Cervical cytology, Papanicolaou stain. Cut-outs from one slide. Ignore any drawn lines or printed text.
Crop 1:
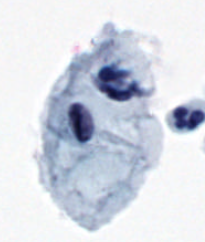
Finding: intermediate squamous cell(s)
Category: normal cellular component
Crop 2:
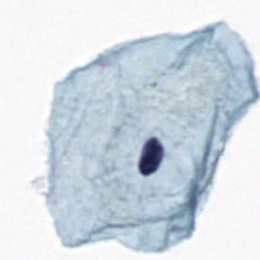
Finding: intermediate squamous cell(s)
Category: normal cellular component
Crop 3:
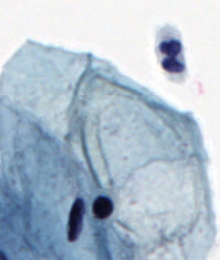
Finding: superficial squamous cell(s)
Category: normal cellular component
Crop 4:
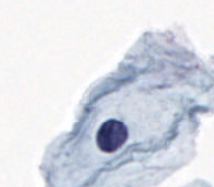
Finding: intermediate squamous cell(s)
Category: normal cellular component
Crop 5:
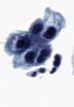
Finding: LSIL
Category: epithelial cell abnormality, squamous
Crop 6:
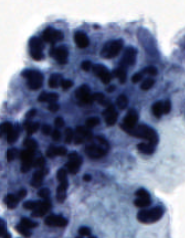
Finding: polymorphonuclear neutrophil(s)